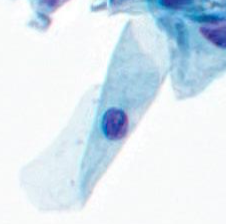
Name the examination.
Cervical cytology, Papanicolaou stain.
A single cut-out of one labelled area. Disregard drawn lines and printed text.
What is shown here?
The finding here is superficial squamous cell(s).